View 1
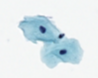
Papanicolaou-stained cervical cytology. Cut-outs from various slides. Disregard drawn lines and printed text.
Read as superficial squamous cell(s).
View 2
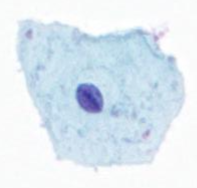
Seen here: intermediate squamous cell(s) (category: normal cellular component).
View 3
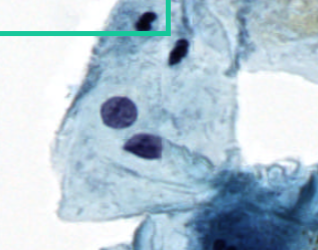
Read as intermediate squamous cell(s).
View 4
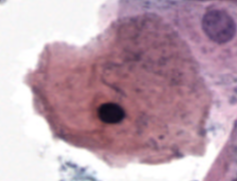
The finding here is superficial squamous cell(s).
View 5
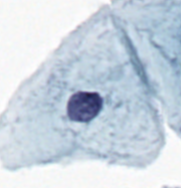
Read as intermediate squamous cell(s).
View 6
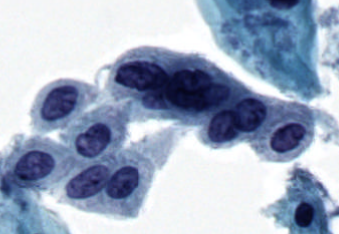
Seen here: atypical squamous cells, cannot exclude HSIL (ASC-H) (category: epithelial cell abnormality, squamous).